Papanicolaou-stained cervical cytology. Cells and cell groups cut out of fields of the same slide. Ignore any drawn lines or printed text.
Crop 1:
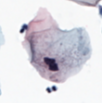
Finding: atypical squamous cells of undetermined significance (ASC-US)
Category: epithelial cell abnormality, squamous
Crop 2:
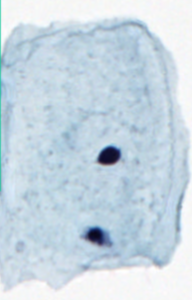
Finding: superficial squamous cell(s)
Category: normal cellular component
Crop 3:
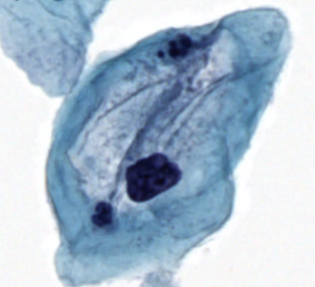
Finding: LSIL
Category: epithelial cell abnormality, squamous
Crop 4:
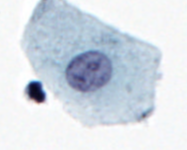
Finding: parabasal cell(s)
Category: normal cellular component
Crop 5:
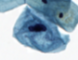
Finding: atypical squamous cells of undetermined significance (ASC-US)
Category: epithelial cell abnormality, squamous
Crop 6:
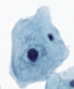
Finding: LSIL
Category: epithelial cell abnormality, squamous